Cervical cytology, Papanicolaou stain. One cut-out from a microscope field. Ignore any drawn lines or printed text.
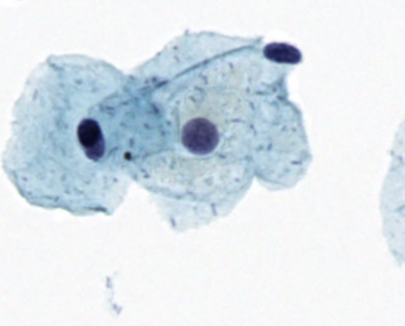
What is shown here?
The finding here is intermediate squamous cell(s).